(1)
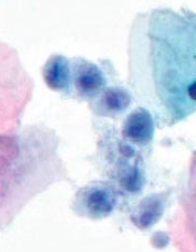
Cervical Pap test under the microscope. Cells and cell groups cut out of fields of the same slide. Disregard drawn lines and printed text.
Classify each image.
The finding here is Trichomonas vaginalis.
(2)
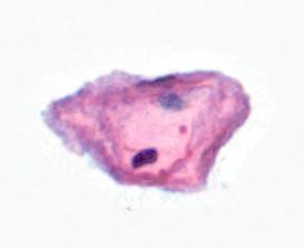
Interpretation: superficial squamous cell(s).
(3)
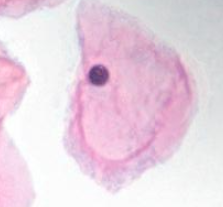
Interpretation: superficial squamous cell(s).
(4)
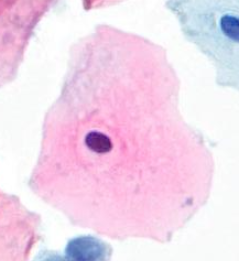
Superficial squamous cell(s). Category: normal cellular component.
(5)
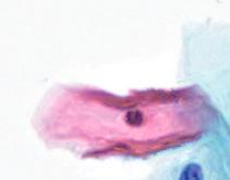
Interpretation: superficial squamous cell(s).